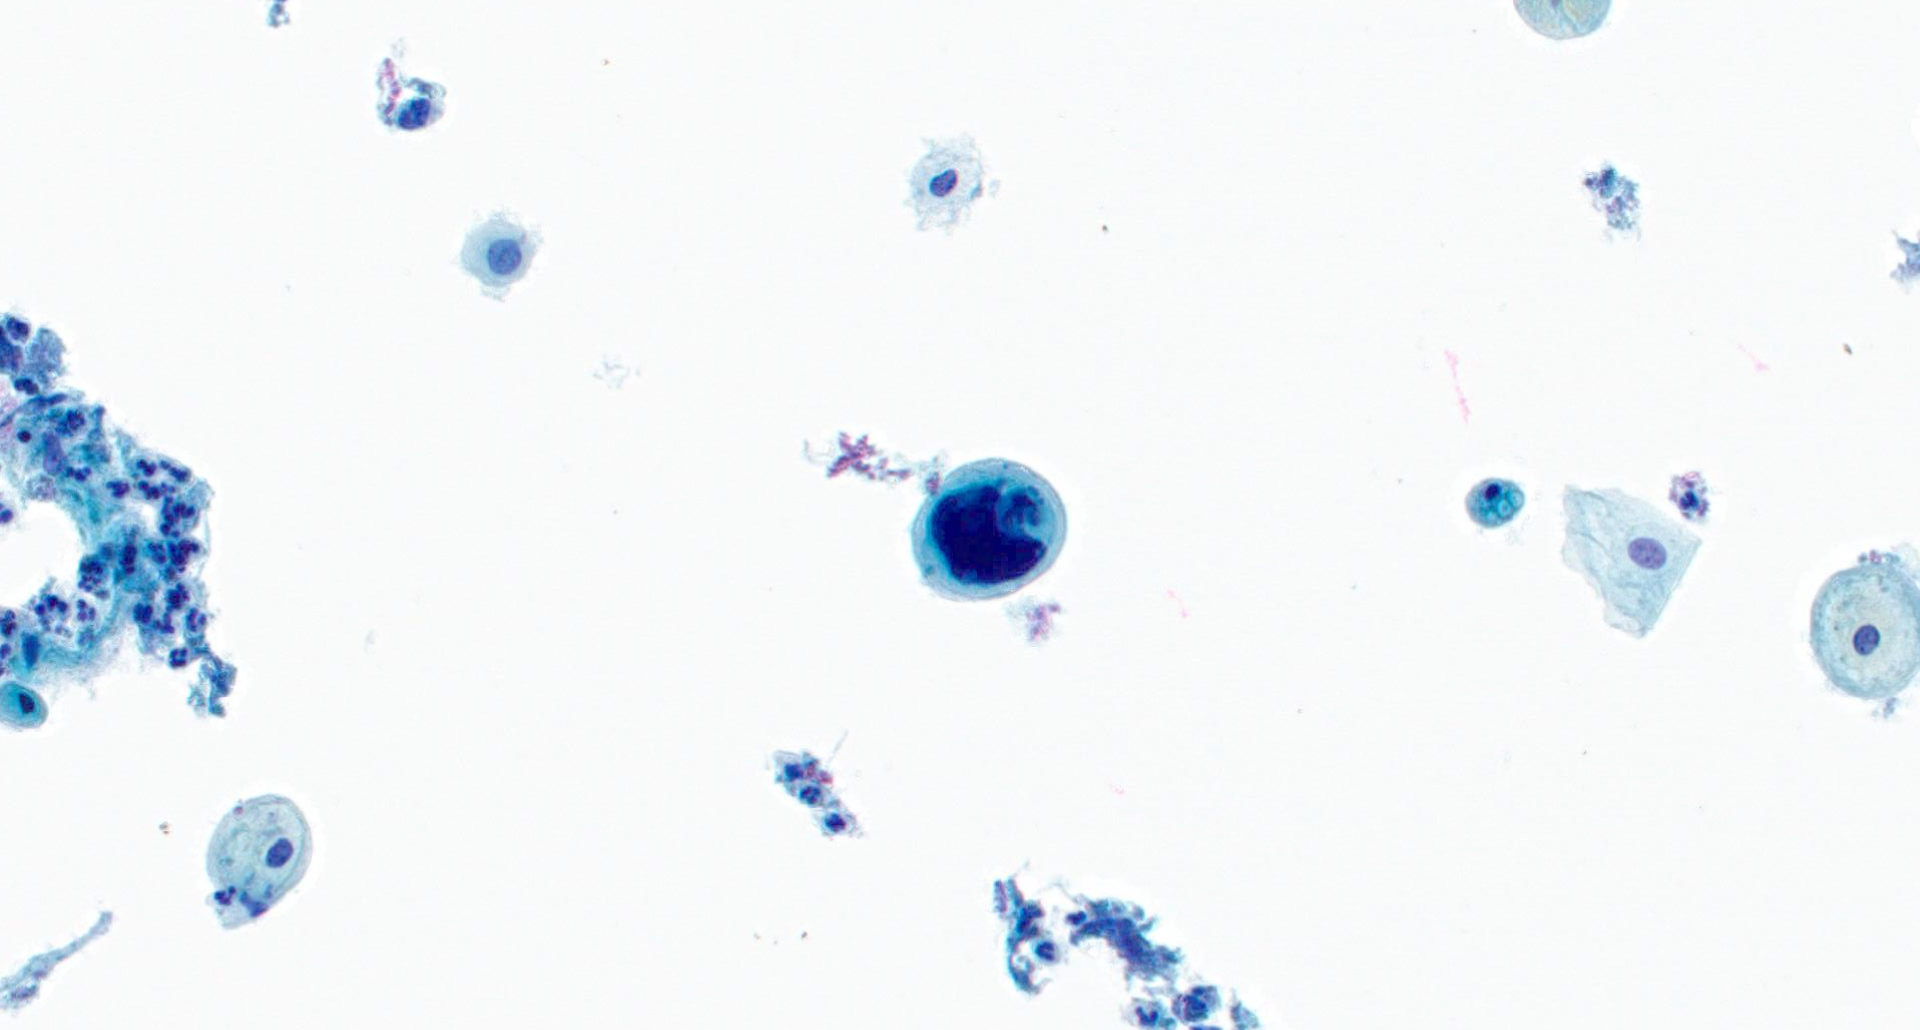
Papanicolaou-stained cervical cytology.
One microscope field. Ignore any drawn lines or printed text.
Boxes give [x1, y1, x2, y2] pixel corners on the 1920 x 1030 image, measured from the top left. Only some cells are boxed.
1. Intermediate squamous cell(s): [185, 754, 344, 970]
2. Parabasal cell(s): [437, 186, 571, 332]
3. HSIL: [884, 413, 1115, 660]
4. Intermediate squamous cell(s): [1538, 457, 1764, 695]